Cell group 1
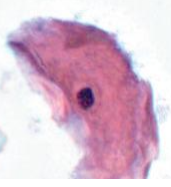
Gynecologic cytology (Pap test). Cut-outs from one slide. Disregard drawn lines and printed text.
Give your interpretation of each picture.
Seen here: superficial squamous cell(s) (category: normal cellular component).
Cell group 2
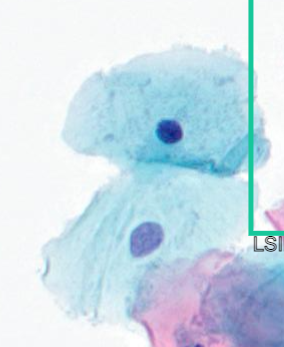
This shows intermediate squamous cell(s).
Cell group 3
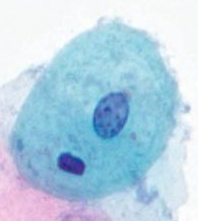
Interpretation: intermediate squamous cell(s).
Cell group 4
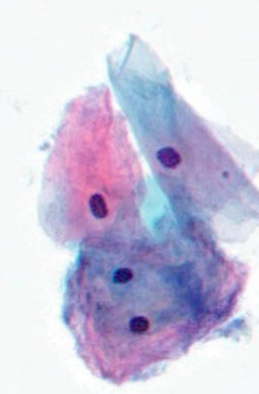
The finding here is superficial squamous cell(s).